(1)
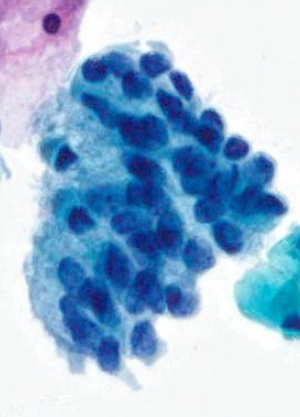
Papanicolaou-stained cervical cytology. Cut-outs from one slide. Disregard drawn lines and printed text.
Endocervical glandular cell(s).
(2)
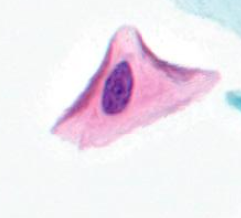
This shows low-grade squamous intraepithelial lesion (LSIL).
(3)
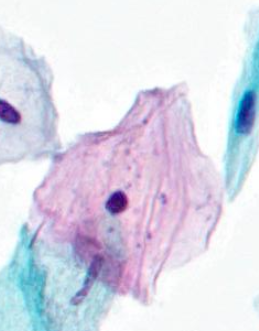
Read as superficial squamous cell(s).
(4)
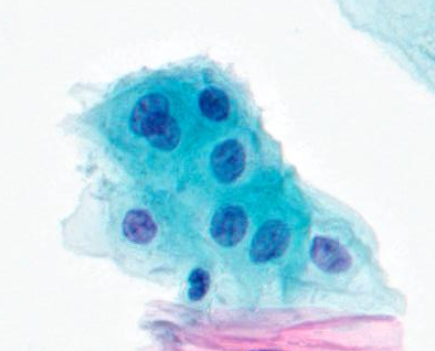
The finding here is atypical squamous cells of undetermined significance (ASC-US).
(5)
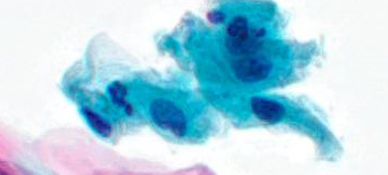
Low-grade squamous intraepithelial lesion (LSIL).
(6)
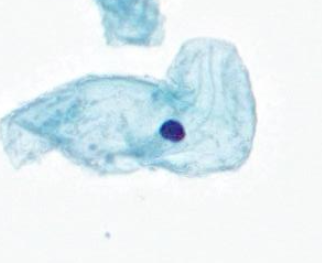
Superficial squamous cell(s).
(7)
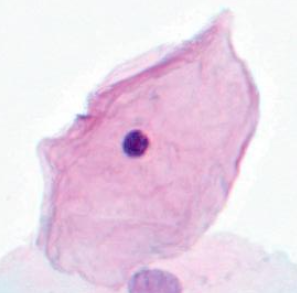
Superficial squamous cell(s).
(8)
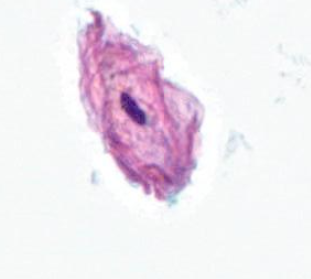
Superficial squamous cell(s).